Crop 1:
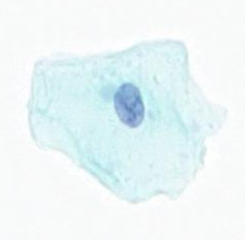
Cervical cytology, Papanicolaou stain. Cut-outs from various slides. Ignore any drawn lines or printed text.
Read as intermediate squamous cell(s).
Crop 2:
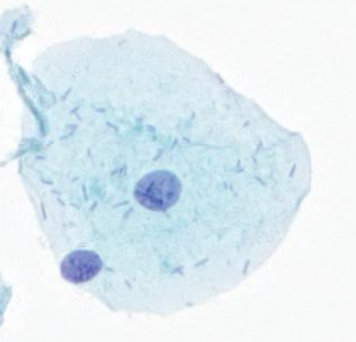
Interpretation: intermediate squamous cell(s).
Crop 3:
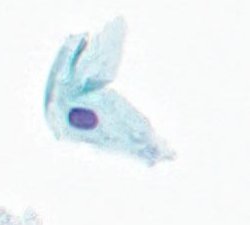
Interpretation: intermediate squamous cell(s).
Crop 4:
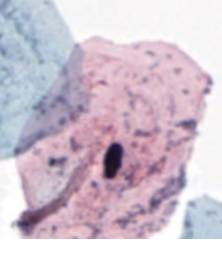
The finding here is superficial squamous cell(s).